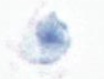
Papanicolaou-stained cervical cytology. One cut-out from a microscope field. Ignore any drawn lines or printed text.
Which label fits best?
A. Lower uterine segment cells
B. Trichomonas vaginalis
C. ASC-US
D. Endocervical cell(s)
B. Trichomonas vaginalis